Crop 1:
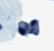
Cervical Pap test under the microscope.
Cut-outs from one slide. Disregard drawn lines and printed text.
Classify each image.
The finding here is endocervical glandular cell(s).
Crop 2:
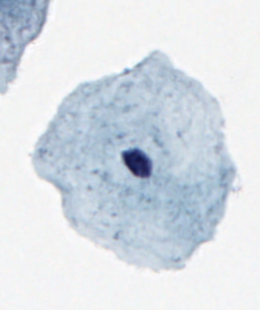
Read as superficial squamous cell(s).
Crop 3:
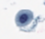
Parabasal cell(s).
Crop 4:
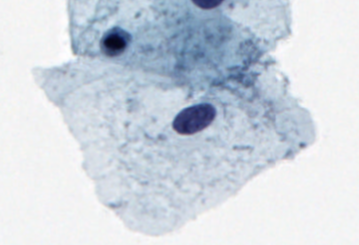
Superficial squamous cell(s). Category: normal cellular component.
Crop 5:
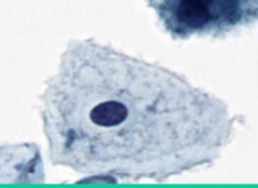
Seen here: superficial squamous cell(s) (category: normal cellular component).
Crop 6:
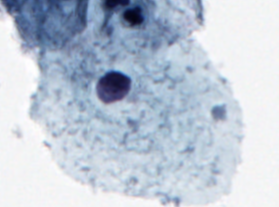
Interpretation: superficial squamous cell(s).
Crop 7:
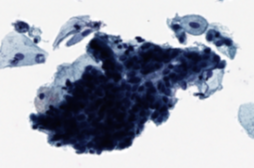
The finding here is parabasal cell(s).
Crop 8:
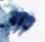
This shows endocervical glandular cell(s).